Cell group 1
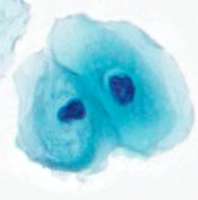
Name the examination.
Papanicolaou-stained cervical cytology.
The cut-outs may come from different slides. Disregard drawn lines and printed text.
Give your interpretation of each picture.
Interpretation: squamous metaplasia.
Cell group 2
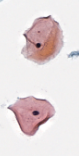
Superficial squamous cell(s).
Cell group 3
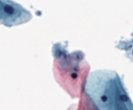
Read as Trichomonas vaginalis.
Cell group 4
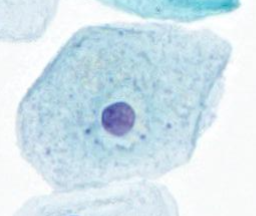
This shows intermediate squamous cell(s).
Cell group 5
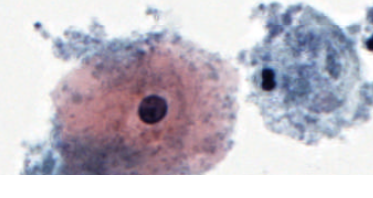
The finding here is shift in flora suggestive of bacterial vaginosis.